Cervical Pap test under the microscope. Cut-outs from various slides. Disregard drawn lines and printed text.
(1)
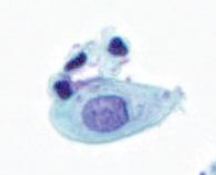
Interpretation: ASC-H.
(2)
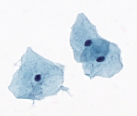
Read as intermediate squamous cell(s).
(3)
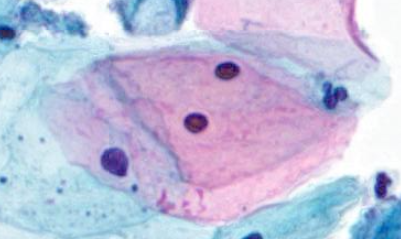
The finding here is superficial squamous cell(s).
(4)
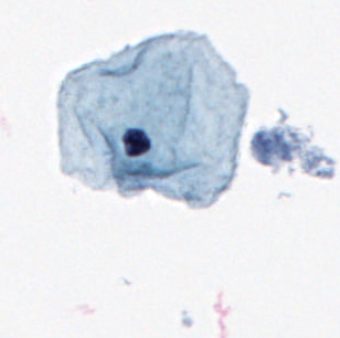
Seen here: intermediate squamous cell(s) (category: normal cellular component).
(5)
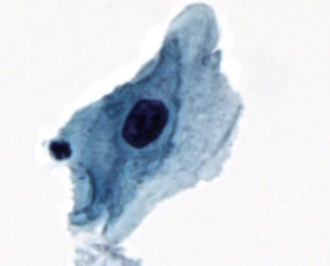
Read as LSIL.
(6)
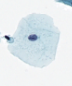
Read as intermediate squamous cell(s).